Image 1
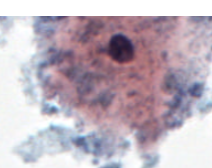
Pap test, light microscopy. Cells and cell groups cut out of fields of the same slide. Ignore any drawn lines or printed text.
This shows Gardnerella vaginalis.
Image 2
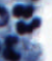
This shows polymorphonuclear neutrophil(s).
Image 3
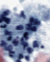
Read as polymorphonuclear neutrophil(s).
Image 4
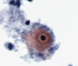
Interpretation: Gardnerella vaginalis.